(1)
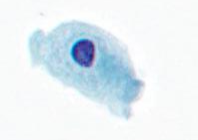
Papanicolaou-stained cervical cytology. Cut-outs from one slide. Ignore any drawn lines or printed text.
The finding here is ASC-US.
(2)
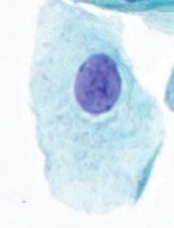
The finding here is ASC-US.
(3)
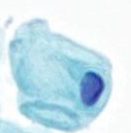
Read as intermediate squamous cell(s).